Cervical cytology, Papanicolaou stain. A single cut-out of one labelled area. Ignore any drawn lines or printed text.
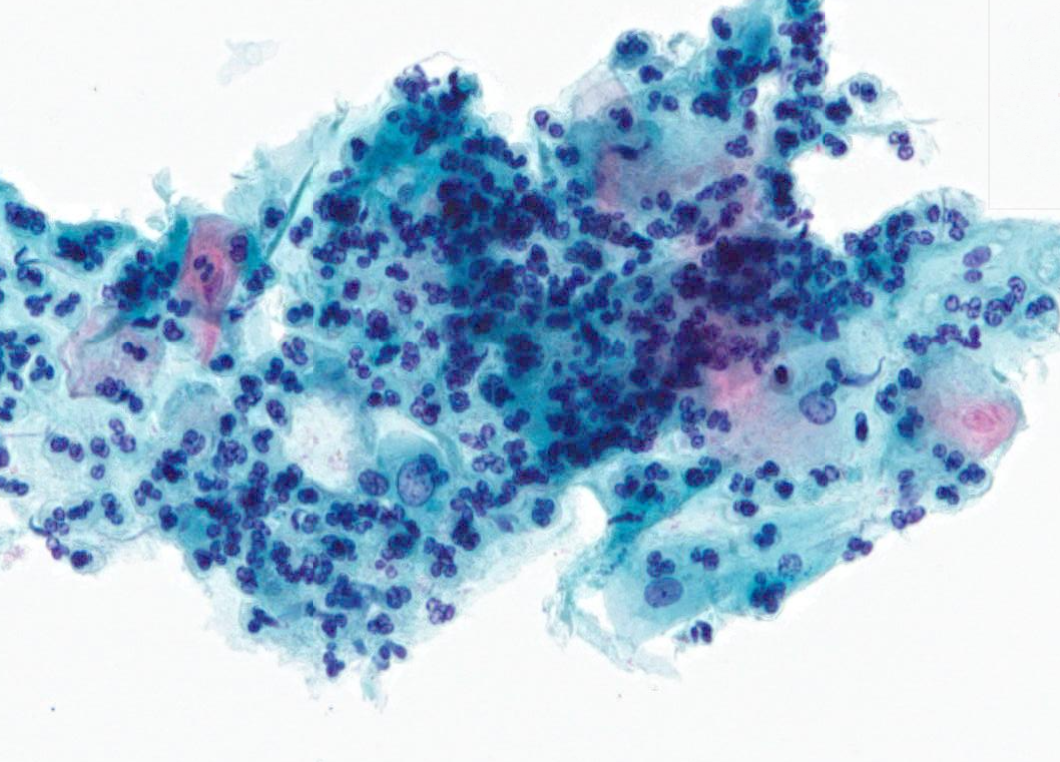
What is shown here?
Read as polymorphonuclear neutrophil(s).